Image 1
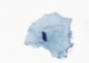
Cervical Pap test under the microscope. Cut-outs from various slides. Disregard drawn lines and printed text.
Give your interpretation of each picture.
The finding here is superficial squamous cell(s).
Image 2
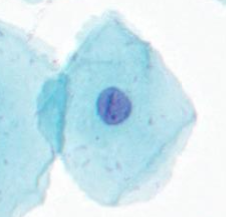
This shows intermediate squamous cell(s).
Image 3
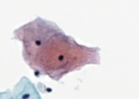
The finding here is superficial squamous cell(s).
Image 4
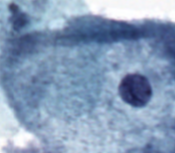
Seen here: Gardnerella vaginalis (shift in flora suggestive of bacterial vaginosis) (category: organism).
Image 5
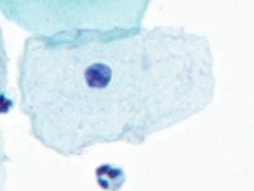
Seen here: intermediate squamous cell(s) (category: normal cellular component).
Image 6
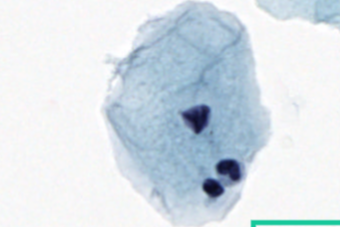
Superficial squamous cell(s). Category: normal cellular component.
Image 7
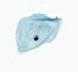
Superficial squamous cell(s).
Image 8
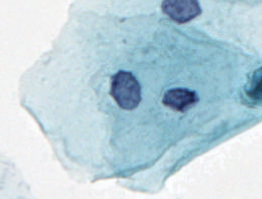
Intermediate squamous cell(s).